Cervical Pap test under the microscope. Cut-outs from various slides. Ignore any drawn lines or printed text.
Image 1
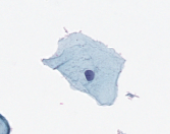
Seen here: intermediate squamous cell(s) (category: normal cellular component).
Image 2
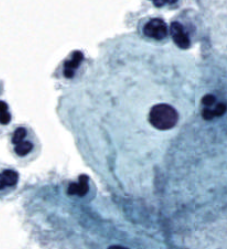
Intermediate squamous cell(s). Category: normal cellular component.
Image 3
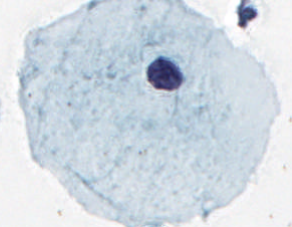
Interpretation: intermediate squamous cell(s).
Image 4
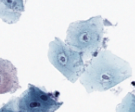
Read as squamous cell(s) with a perinuclear halo.
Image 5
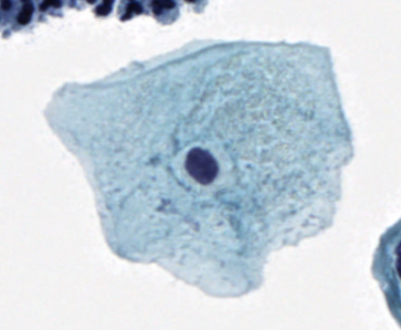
Seen here: intermediate squamous cell(s) (category: normal cellular component).